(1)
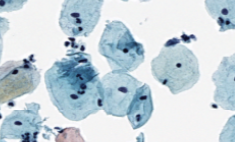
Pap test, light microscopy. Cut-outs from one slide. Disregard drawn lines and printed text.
Finding: intermediate squamous cell(s)
Category: normal cellular component
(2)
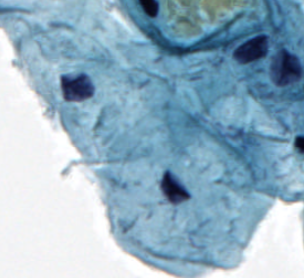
Finding: intermediate squamous cell(s)
Category: normal cellular component
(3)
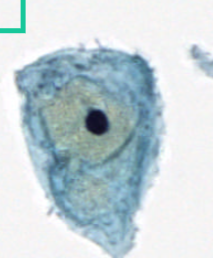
Finding: intermediate squamous cell(s)
Category: normal cellular component
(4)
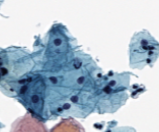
Finding: intermediate squamous cell(s)
Category: normal cellular component